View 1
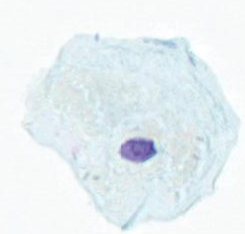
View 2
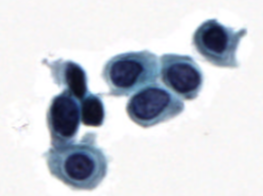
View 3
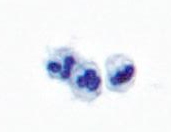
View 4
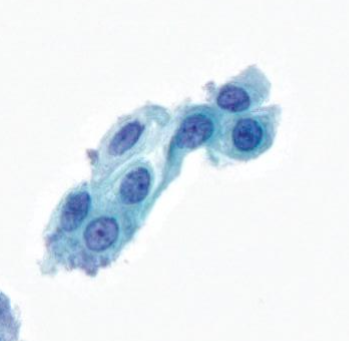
Cervical cytology, Papanicolaou stain.
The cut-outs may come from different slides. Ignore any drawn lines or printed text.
View 1: intermediate squamous cell(s)
View 2: high-grade squamous intraepithelial lesion (HSIL)
View 3: polymorphonuclear neutrophil(s)
View 4: squamous metaplasia